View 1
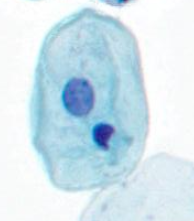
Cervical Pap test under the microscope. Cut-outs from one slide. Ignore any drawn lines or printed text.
Intermediate squamous cell(s). Category: normal cellular component.
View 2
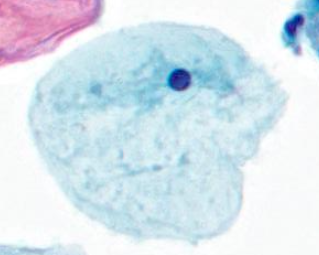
The finding here is superficial squamous cell(s).
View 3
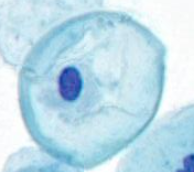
Read as intermediate squamous cell(s).
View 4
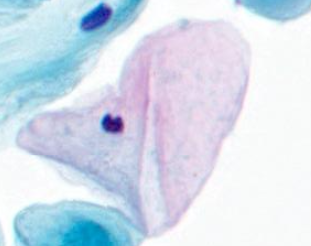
Superficial squamous cell(s).
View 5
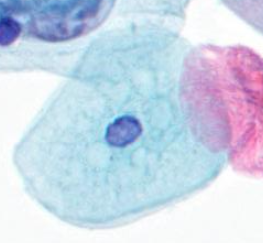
Interpretation: intermediate squamous cell(s).